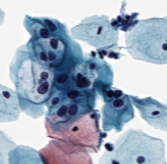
Gynecologic cytology (Pap test).
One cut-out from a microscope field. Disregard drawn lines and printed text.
Interpretation: LSIL.